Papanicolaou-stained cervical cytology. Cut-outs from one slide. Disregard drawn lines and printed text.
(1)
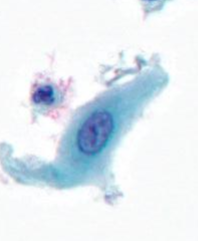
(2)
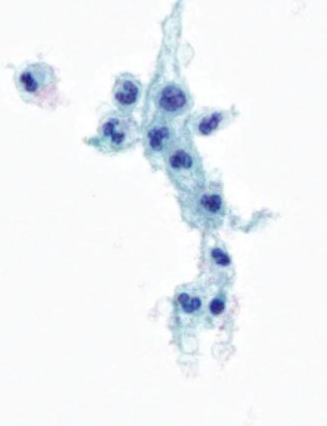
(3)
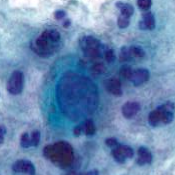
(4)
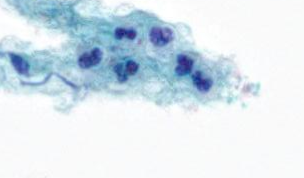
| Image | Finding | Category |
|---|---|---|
| 1 | squamous metaplasia | non-neoplastic finding |
| 2 | polymorphonuclear neutrophil(s) | - |
| 3 | ASC-H | epithelial cell abnormality, squamous |
| 4 | polymorphonuclear neutrophil(s) | - |